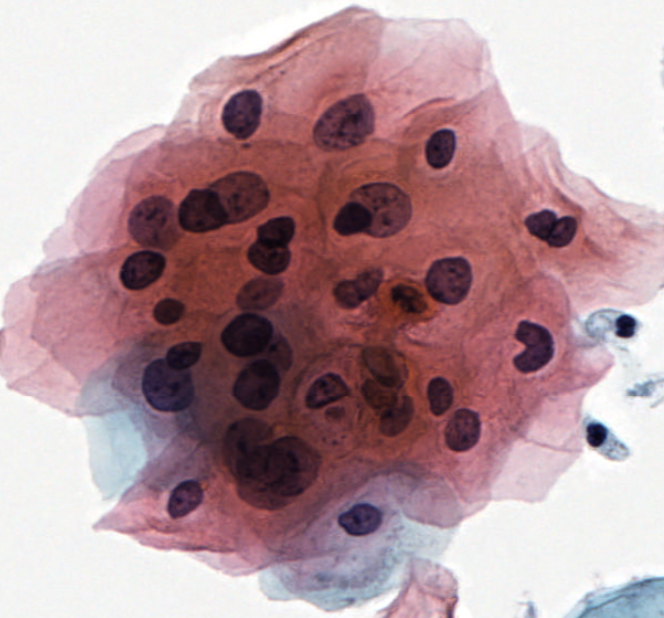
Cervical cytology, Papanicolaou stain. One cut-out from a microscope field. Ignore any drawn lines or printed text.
Finding: atypical squamous cells of undetermined significance (ASC-US)
Category: epithelial cell abnormality, squamous